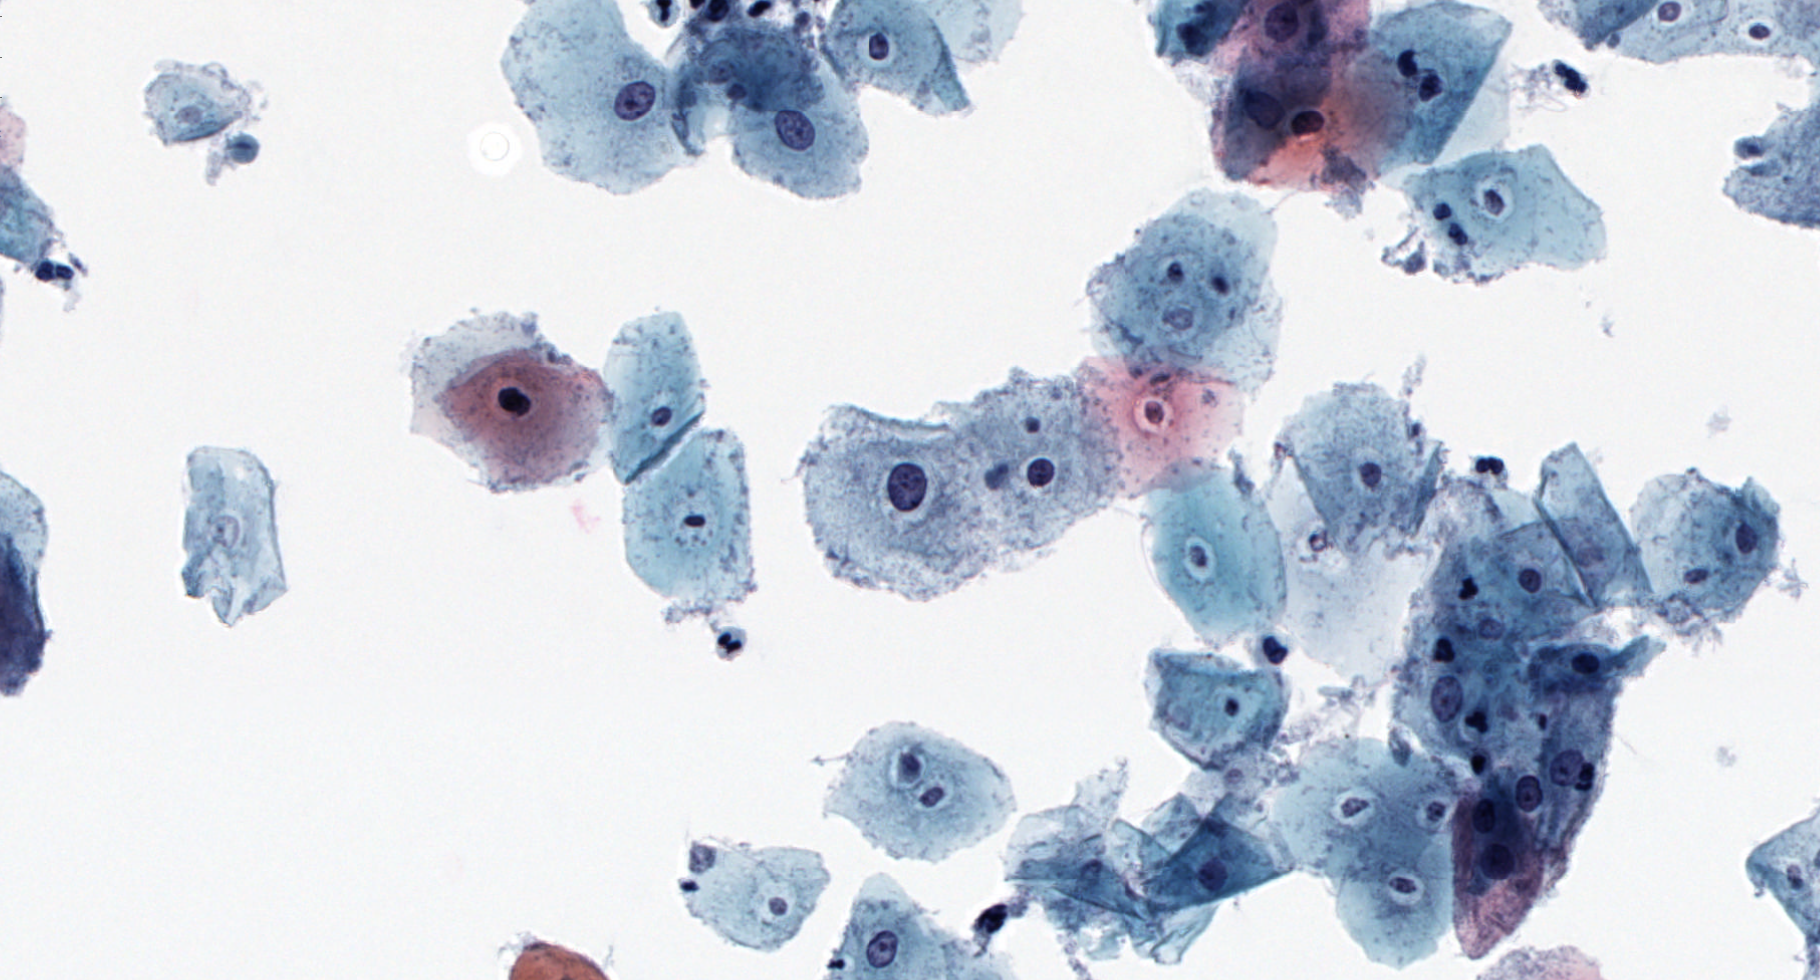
Papanicolaou-stained cervical cytology.
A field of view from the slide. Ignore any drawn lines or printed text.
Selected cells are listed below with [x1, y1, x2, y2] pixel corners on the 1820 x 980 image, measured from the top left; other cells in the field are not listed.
- [166, 87, 318, 216]: Trichomonas vaginalis
- [642, 813, 754, 903]: Trichomonas vaginalis
- [771, 665, 1067, 908]: squamous cell(s) with a perinuclear halo
- [1082, 440, 1336, 676]: squamous cell(s) with a perinuclear halo
- [1344, 75, 1658, 350]: squamous cell(s) with a perinuclear halo